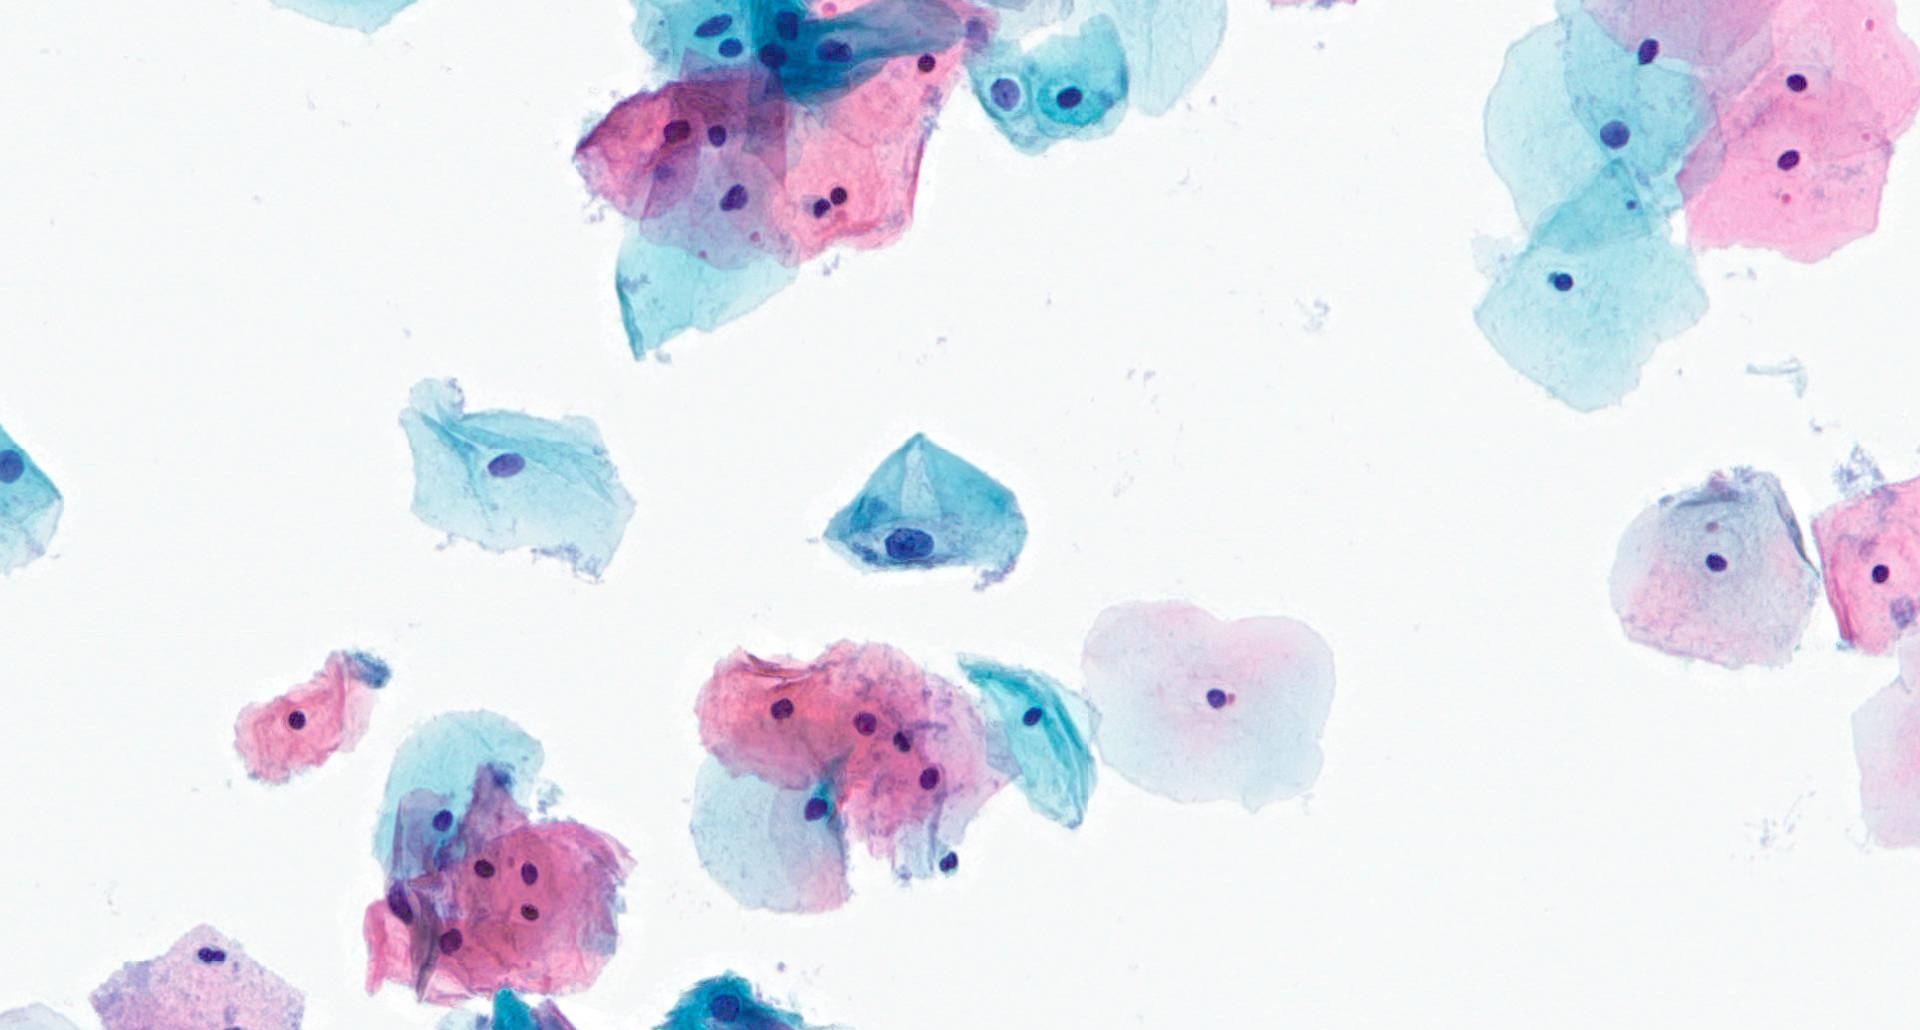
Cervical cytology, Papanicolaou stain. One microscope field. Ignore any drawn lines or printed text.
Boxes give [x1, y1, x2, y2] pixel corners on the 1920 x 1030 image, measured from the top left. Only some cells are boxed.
1. Intermediate squamous cell(s): [354, 338, 683, 622]
2. ASC-US: [762, 381, 1074, 629]
3. Squamous cell(s) with repair: [905, 0, 1157, 234]
4. Superficial squamous cell(s): [1423, 0, 1920, 442]